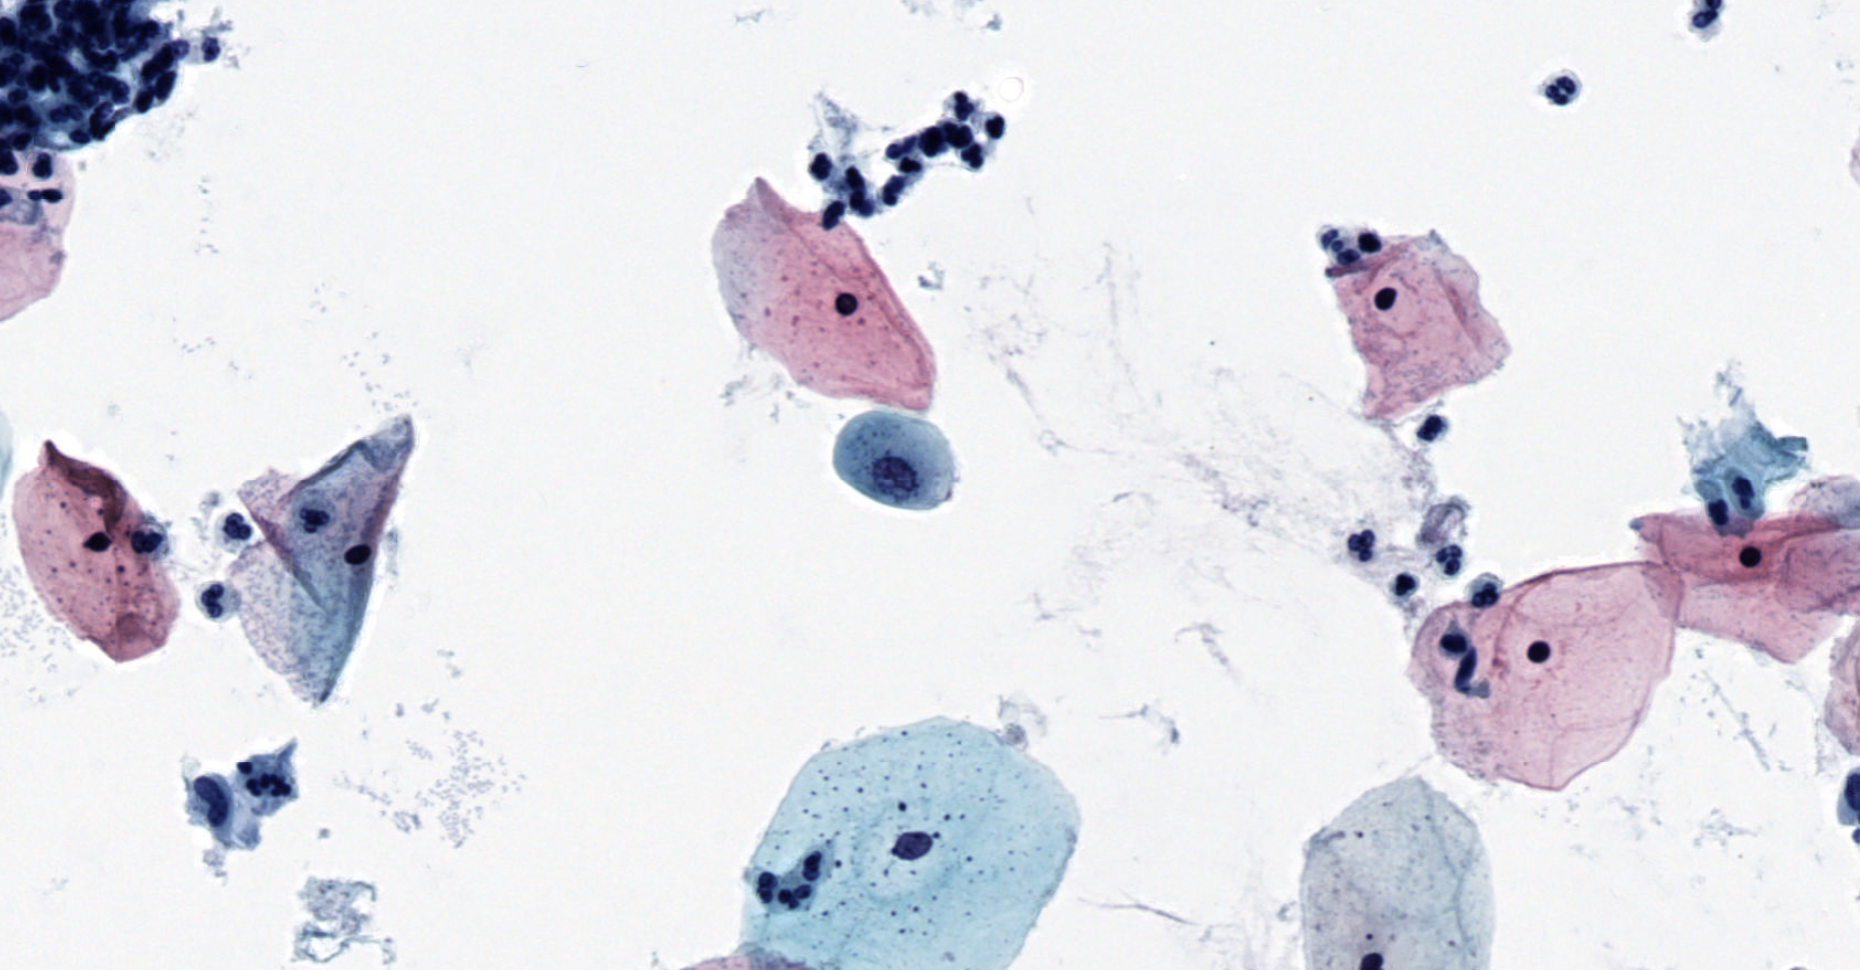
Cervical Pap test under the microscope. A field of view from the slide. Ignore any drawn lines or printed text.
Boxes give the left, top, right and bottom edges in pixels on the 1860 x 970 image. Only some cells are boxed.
Parabasal cell(s) at left=811, top=388, right=990, bottom=556